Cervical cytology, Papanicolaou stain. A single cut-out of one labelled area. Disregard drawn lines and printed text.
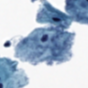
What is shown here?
Interpretation: Gardnerella vaginalis (shift in flora suggestive of bacterial vaginosis).